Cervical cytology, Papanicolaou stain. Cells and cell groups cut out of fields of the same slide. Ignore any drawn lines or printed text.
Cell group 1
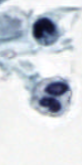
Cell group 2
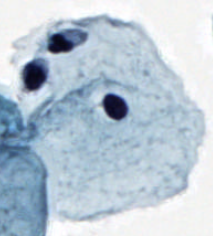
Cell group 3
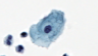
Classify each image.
Cell group 1: neutrophil(s)
Cell group 2: intermediate squamous cell(s)
Cell group 3: intermediate squamous cell(s)